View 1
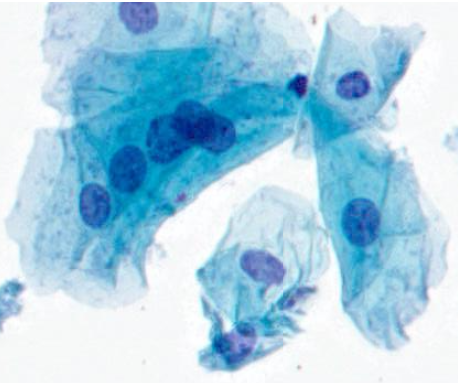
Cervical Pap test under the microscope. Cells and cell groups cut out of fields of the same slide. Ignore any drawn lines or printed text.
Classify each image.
Intermediate squamous cell(s). Category: normal cellular component.
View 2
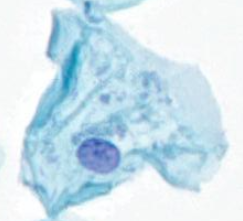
The finding here is intermediate squamous cell(s).
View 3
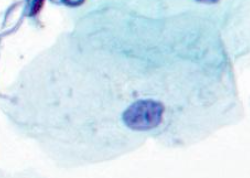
This shows intermediate squamous cell(s).
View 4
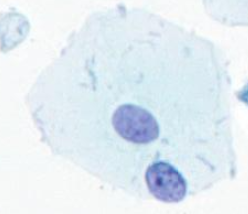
The finding here is intermediate squamous cell(s).
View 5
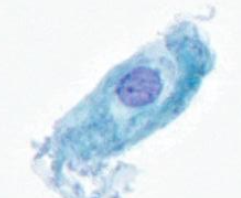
The finding here is intermediate squamous cell(s).